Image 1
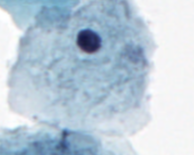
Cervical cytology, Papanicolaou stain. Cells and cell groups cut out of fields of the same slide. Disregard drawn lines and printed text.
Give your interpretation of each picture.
Superficial squamous cell(s).
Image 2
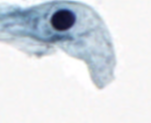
Superficial squamous cell(s).
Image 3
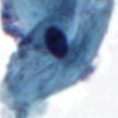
The finding here is superficial squamous cell(s).
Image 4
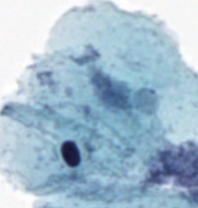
Interpretation: superficial squamous cell(s).